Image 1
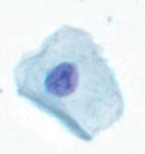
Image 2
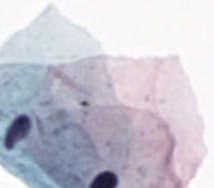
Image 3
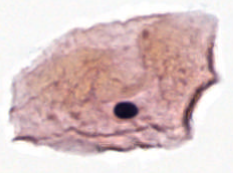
Cervical cytology, Papanicolaou stain.
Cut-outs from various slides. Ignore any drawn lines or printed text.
Image 1: intermediate squamous cell(s)
Image 2: superficial squamous cell(s)
Image 3: superficial squamous cell(s)